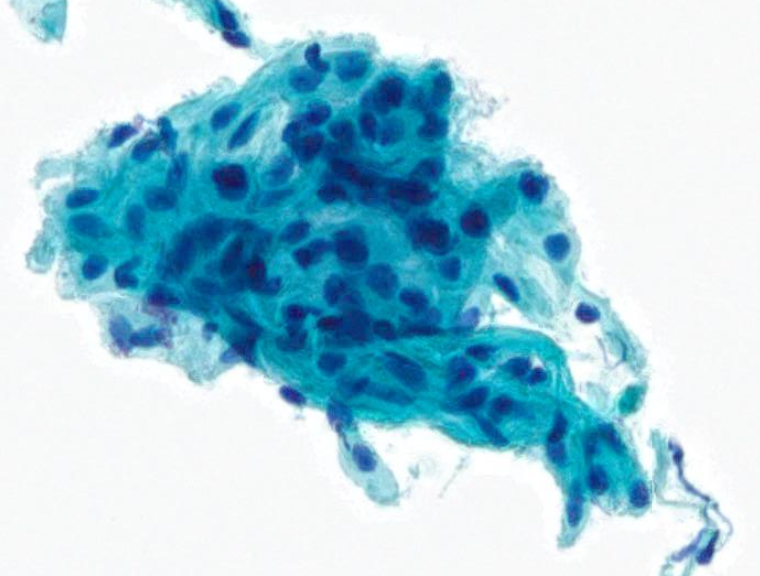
Papanicolaou-stained cervical cytology.
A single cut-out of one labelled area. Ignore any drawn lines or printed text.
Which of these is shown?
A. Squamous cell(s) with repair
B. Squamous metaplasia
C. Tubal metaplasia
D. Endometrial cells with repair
B. Squamous metaplasia